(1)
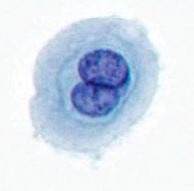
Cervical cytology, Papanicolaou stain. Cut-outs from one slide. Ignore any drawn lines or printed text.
{"finding": "ASC-H", "category": "epithelial cell abnormality, squamous"}
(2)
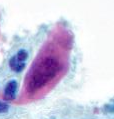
{"finding": "HSIL", "category": "epithelial cell abnormality, squamous"}
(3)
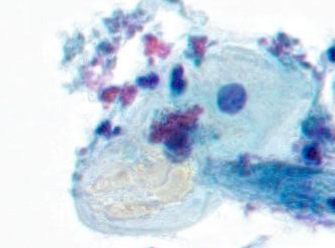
{"finding": "intermediate squamous cell(s)", "category": "normal cellular component"}
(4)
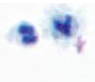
{"finding": "neutrophil(s)"}